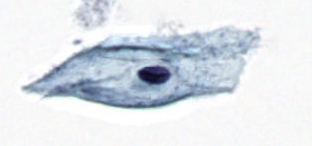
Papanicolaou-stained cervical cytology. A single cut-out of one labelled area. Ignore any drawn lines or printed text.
Superficial squamous cell(s). Category: normal cellular component.